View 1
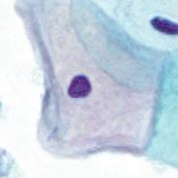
Cervical Pap test under the microscope.
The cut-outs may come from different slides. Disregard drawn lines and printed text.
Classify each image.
The finding here is superficial squamous cell(s).
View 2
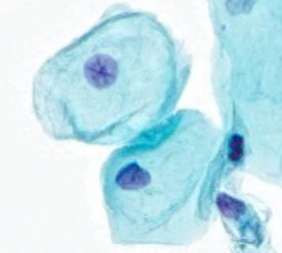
Read as intermediate squamous cell(s).
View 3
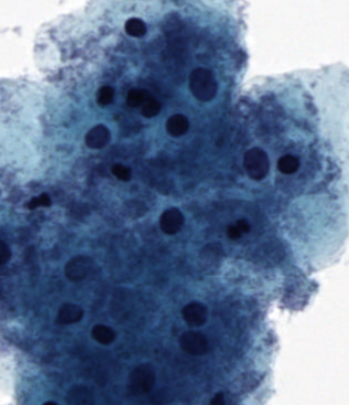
Interpretation: Gardnerella vaginalis (shift in flora suggestive of bacterial vaginosis).
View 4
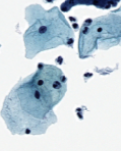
Read as intermediate squamous cell(s).
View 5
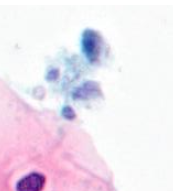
Trichomonas vaginalis.
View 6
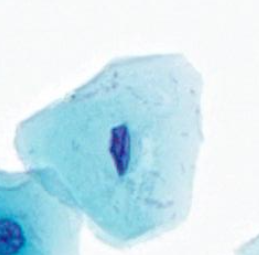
Superficial squamous cell(s). Category: normal cellular component.
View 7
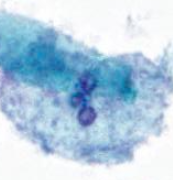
Seen here: Gardnerella vaginalis (shift in flora suggestive of bacterial vaginosis) (category: organism).
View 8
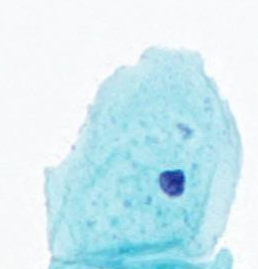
This shows intermediate squamous cell(s).